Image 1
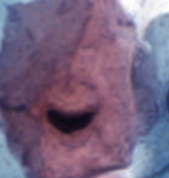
Gynecologic cytology (Pap test).
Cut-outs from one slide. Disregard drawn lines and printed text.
Finding: superficial squamous cell(s)
Category: normal cellular component
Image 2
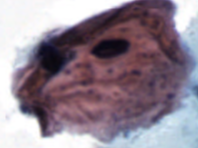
Finding: superficial squamous cell(s)
Category: normal cellular component
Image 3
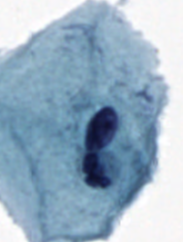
Finding: superficial squamous cell(s)
Category: normal cellular component
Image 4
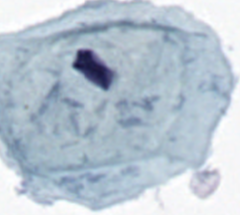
Finding: superficial squamous cell(s)
Category: normal cellular component